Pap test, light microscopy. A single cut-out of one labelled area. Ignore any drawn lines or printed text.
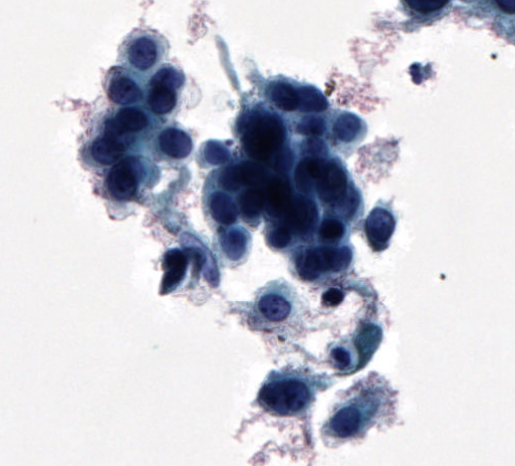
This shows squamous cell carcinoma.